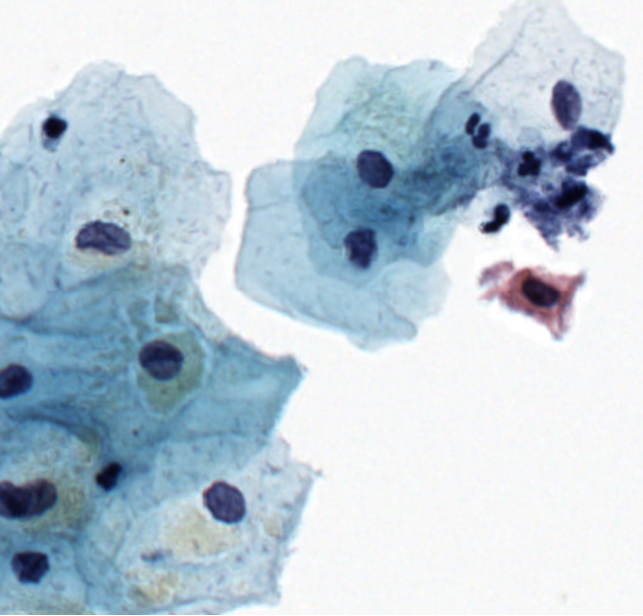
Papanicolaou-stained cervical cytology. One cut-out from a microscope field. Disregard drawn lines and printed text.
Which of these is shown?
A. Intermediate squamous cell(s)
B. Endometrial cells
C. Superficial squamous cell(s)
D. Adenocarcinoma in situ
A. Intermediate squamous cell(s)